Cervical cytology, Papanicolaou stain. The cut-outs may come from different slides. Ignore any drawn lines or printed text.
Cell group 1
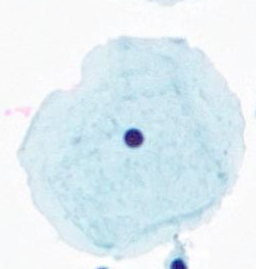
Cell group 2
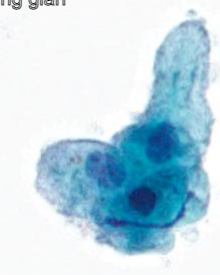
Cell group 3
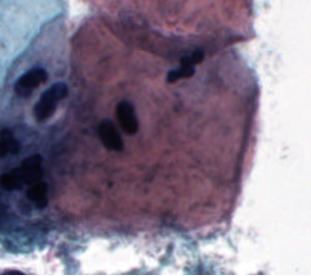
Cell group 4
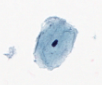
Cell group 1: superficial squamous cell(s)
Cell group 2: squamous metaplasia
Cell group 3: superficial squamous cell(s)
Cell group 4: superficial squamous cell(s)